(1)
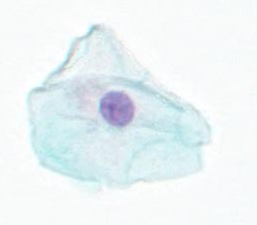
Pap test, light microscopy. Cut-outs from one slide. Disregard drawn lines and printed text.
{"finding": "intermediate squamous cell(s)", "category": "normal cellular component"}
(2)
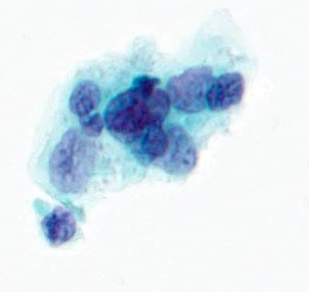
{"finding": "HSIL", "category": "epithelial cell abnormality, squamous"}
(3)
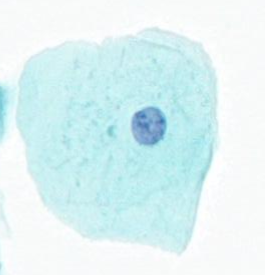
{"finding": "intermediate squamous cell(s)", "category": "normal cellular component"}
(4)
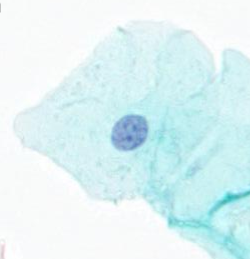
{"finding": "intermediate squamous cell(s)", "category": "normal cellular component"}